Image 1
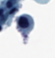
Cervical cytology, Papanicolaou stain.
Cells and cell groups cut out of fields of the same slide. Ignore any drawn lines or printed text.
Seen here: high-grade squamous intraepithelial lesion (HSIL) (category: epithelial cell abnormality, squamous).
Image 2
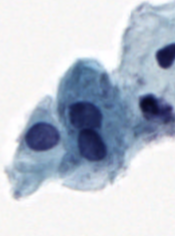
ASC-H. Category: epithelial cell abnormality, squamous.
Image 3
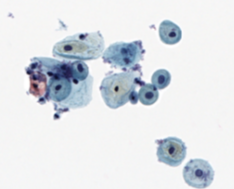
Parabasal cell(s). Category: normal cellular component.
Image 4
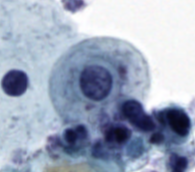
Parabasal cell(s). Category: normal cellular component.